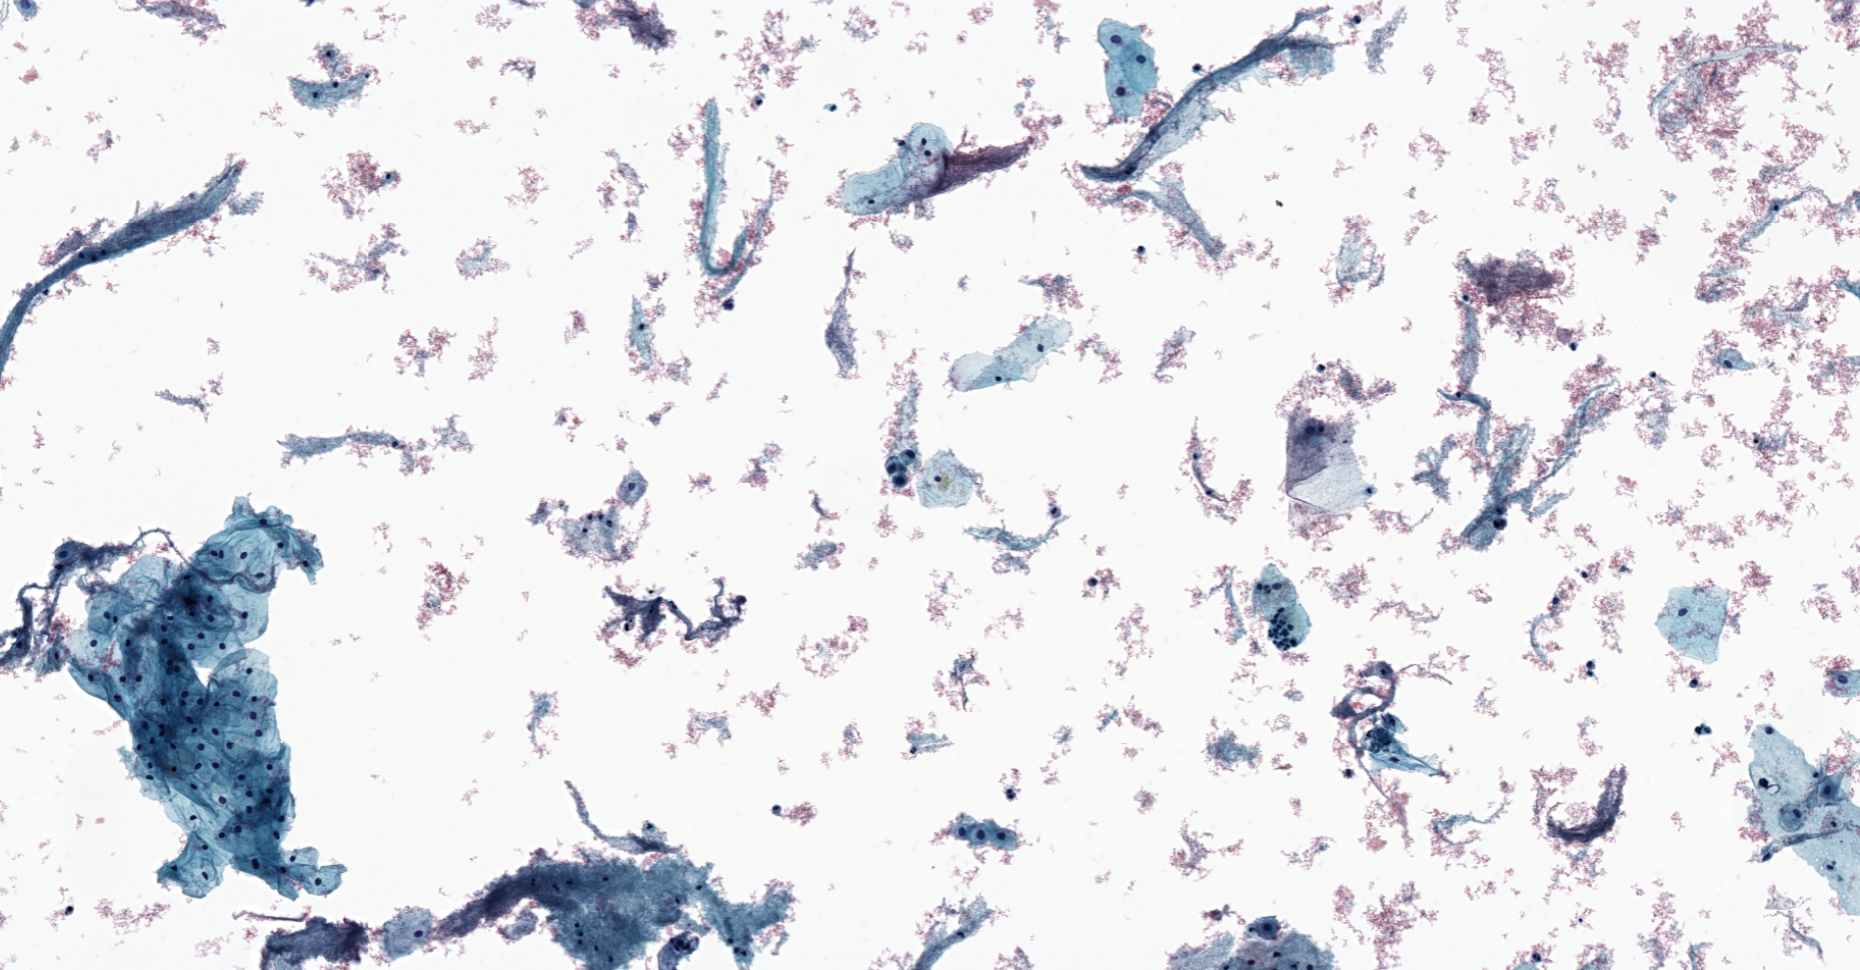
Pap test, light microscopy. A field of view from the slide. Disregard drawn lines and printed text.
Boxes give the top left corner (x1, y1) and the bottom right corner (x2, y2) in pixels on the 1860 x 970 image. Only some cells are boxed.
Squamous metaplasia at x1=36, y1=516, x2=97, y2=599
Squamous metaplasia at x1=932, y1=798, x2=1034, y2=875
Squamous metaplasia at x1=1779, y1=761, x2=1856, y2=839